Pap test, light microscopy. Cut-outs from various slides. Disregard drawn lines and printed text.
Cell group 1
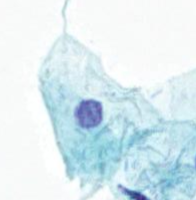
Finding: intermediate squamous cell(s)
Category: normal cellular component
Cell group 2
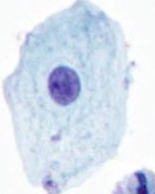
Finding: intermediate squamous cell(s)
Category: normal cellular component
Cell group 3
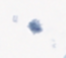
Finding: Trichomonas vaginalis
Category: organism
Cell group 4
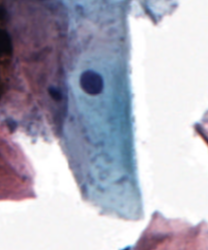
Finding: superficial squamous cell(s)
Category: normal cellular component
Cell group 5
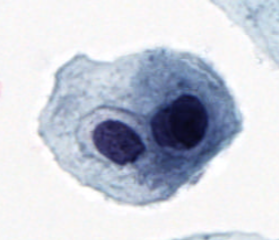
Finding: atypical squamous cells, cannot exclude HSIL (ASC-H)
Category: epithelial cell abnormality, squamous